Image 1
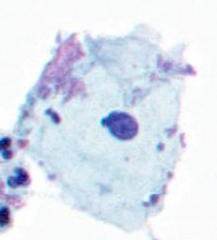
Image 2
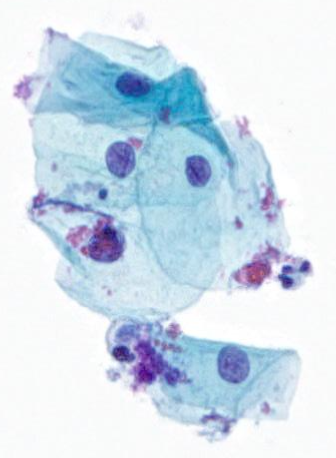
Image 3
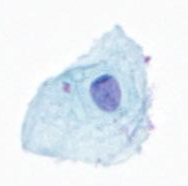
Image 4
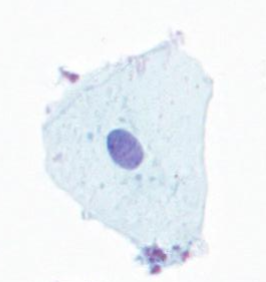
Papanicolaou-stained cervical cytology.
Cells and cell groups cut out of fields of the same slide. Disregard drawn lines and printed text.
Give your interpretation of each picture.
Image 1: intermediate squamous cell(s)
Image 2: intermediate squamous cell(s)
Image 3: atypical squamous cells of undetermined significance (ASC-US)
Image 4: intermediate squamous cell(s)